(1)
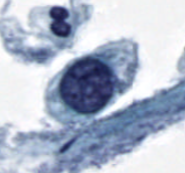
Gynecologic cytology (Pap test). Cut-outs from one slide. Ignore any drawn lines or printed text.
{"finding": "ASC-H", "category": "epithelial cell abnormality, squamous"}
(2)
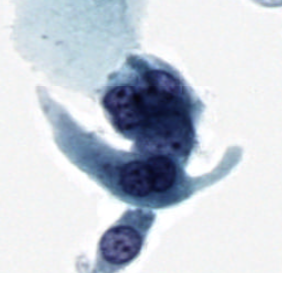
{"finding": "endocervical cell(s)", "category": "normal cellular component"}